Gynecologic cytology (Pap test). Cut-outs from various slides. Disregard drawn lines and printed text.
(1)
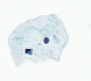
{"finding": "superficial squamous cell(s)", "category": "normal cellular component"}
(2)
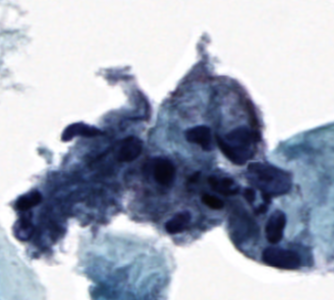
{"finding": "endocervical cell(s)", "category": "normal cellular component"}
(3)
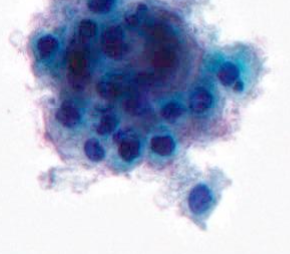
{"finding": "HSIL", "category": "epithelial cell abnormality, squamous"}
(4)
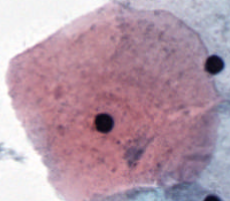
{"finding": "superficial squamous cell(s)", "category": "normal cellular component"}